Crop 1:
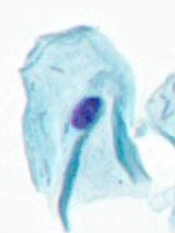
Pap test, light microscopy.
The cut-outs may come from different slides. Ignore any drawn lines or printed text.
Superficial squamous cell(s).
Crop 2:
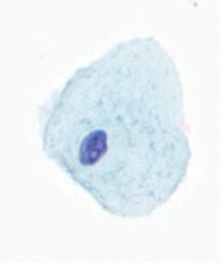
Intermediate squamous cell(s). Category: normal cellular component.
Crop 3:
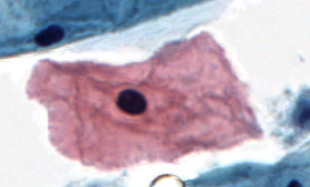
Interpretation: superficial squamous cell(s).
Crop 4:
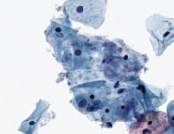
Gardnerella vaginalis (shift in flora suggestive of bacterial vaginosis).
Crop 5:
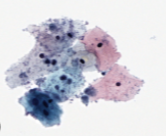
Interpretation: Gardnerella vaginalis (shift in flora suggestive of bacterial vaginosis).
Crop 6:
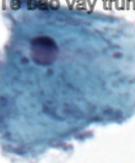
Intermediate squamous cell(s).
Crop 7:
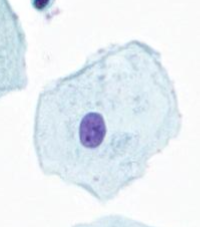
Seen here: intermediate squamous cell(s) (category: normal cellular component).
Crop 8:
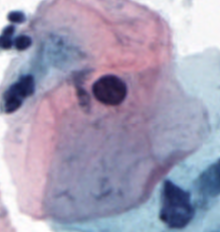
Interpretation: superficial squamous cell(s).